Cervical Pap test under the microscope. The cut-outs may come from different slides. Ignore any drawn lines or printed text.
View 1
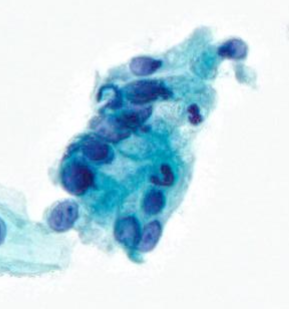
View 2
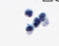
View 1: endocervical glandular cell(s)
View 2: polymorphonuclear neutrophil(s)